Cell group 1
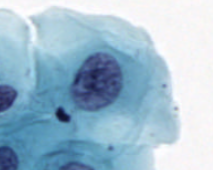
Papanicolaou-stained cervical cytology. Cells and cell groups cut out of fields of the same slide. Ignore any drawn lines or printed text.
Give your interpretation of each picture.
Seen here: ASC-US (category: epithelial cell abnormality, squamous).
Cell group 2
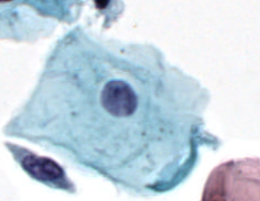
Seen here: intermediate squamous cell(s) (category: normal cellular component).
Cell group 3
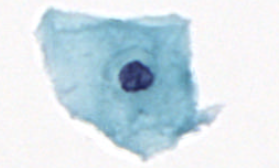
Intermediate squamous cell(s). Category: normal cellular component.
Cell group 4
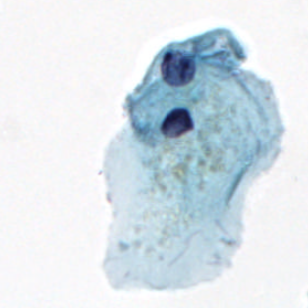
Intermediate squamous cell(s).
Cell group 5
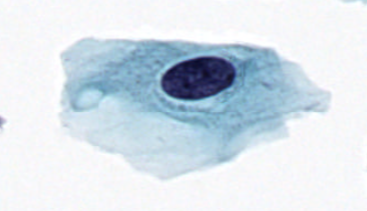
The finding here is ASC-US.
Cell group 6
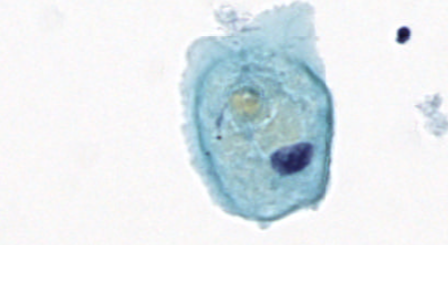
Read as intermediate squamous cell(s).